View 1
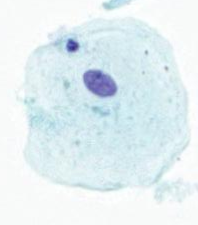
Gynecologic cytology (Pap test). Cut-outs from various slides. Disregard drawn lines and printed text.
Finding: intermediate squamous cell(s)
Category: normal cellular component
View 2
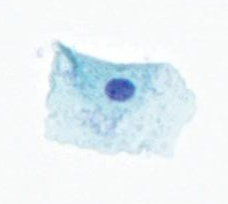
Finding: intermediate squamous cell(s)
Category: normal cellular component
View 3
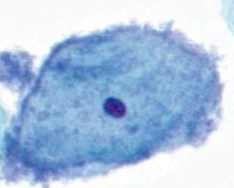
Finding: shift in flora suggestive of bacterial vaginosis
Category: organism